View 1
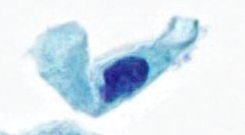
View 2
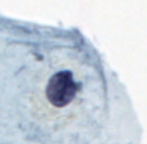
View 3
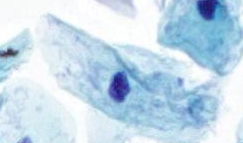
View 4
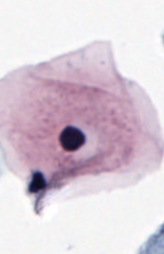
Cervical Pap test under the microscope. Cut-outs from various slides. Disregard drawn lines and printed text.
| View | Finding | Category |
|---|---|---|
| 1 | HSIL | epithelial cell abnormality, squamous |
| 2 | intermediate squamous cell(s) | normal cellular component |
| 3 | ASC-US | epithelial cell abnormality, squamous |
| 4 | superficial squamous cell(s) | normal cellular component |